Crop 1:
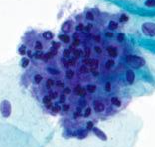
Gynecologic cytology (Pap test).
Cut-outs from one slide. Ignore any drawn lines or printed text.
Finding: polymorphonuclear neutrophil(s)
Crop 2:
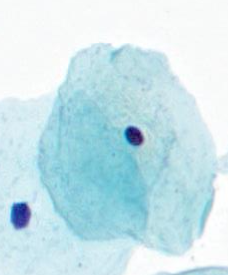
Finding: superficial squamous cell(s)
Category: normal cellular component
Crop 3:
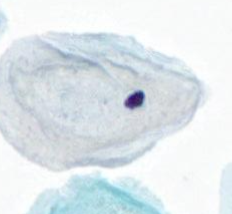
Finding: superficial squamous cell(s)
Category: normal cellular component
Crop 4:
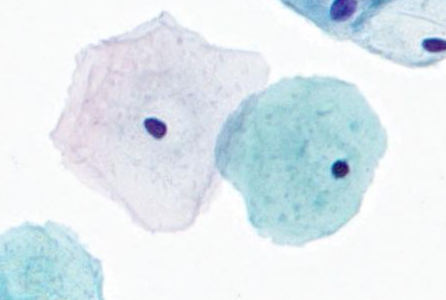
Finding: superficial squamous cell(s)
Category: normal cellular component
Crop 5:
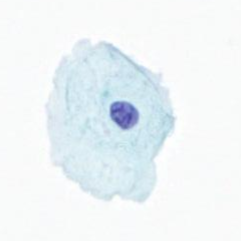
Finding: intermediate squamous cell(s)
Category: normal cellular component
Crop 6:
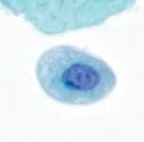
Finding: parabasal cell(s)
Category: normal cellular component